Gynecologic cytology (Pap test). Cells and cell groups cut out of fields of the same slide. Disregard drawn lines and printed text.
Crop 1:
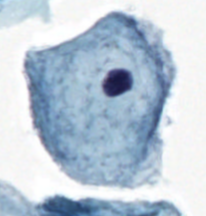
Finding: intermediate squamous cell(s)
Category: normal cellular component
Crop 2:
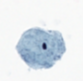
Finding: superficial squamous cell(s)
Category: normal cellular component
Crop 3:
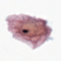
Finding: superficial squamous cell(s)
Category: normal cellular component
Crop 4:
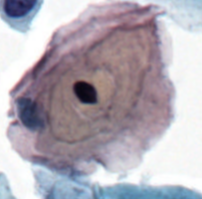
Finding: superficial squamous cell(s)
Category: normal cellular component
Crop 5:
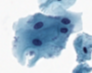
Finding: intermediate squamous cell(s)
Category: normal cellular component
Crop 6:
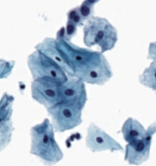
Finding: intermediate squamous cell(s)
Category: normal cellular component